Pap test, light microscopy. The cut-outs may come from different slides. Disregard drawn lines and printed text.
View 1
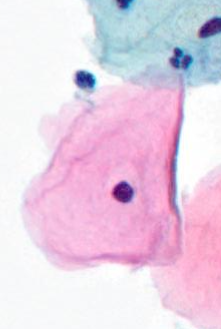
Seen here: superficial squamous cell(s) (category: normal cellular component).
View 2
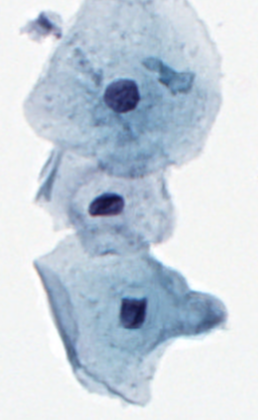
Interpretation: intermediate squamous cell(s).
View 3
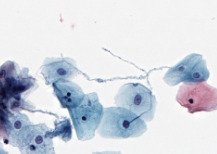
Fungal organisms morphologically consistent with Candida spp. Category: organism.
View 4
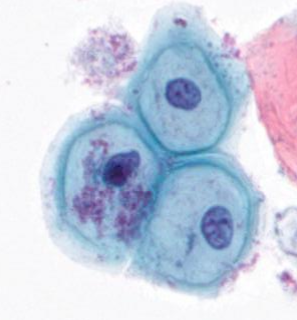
This shows squamous cell(s) with a perinuclear halo.
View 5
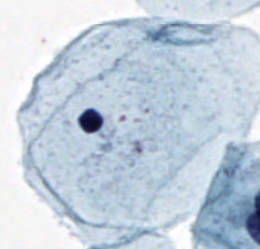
Seen here: superficial squamous cell(s) (category: normal cellular component).